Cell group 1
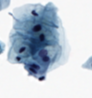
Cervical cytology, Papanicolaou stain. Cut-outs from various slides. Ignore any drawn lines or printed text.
Interpretation: ASC-US.
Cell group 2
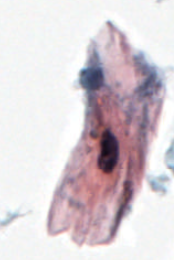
Interpretation: superficial squamous cell(s).
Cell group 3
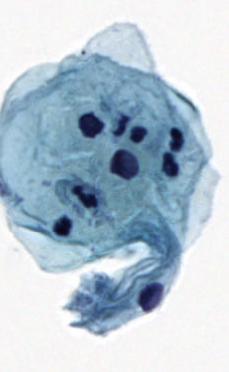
Read as intermediate squamous cell(s).
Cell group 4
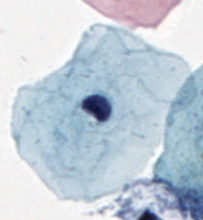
Intermediate squamous cell(s).
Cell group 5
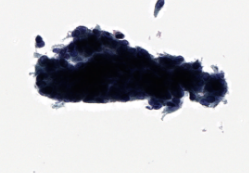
High-grade squamous intraepithelial lesion (HSIL). Category: epithelial cell abnormality, squamous.
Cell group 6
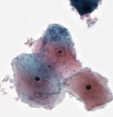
Superficial squamous cell(s). Category: normal cellular component.